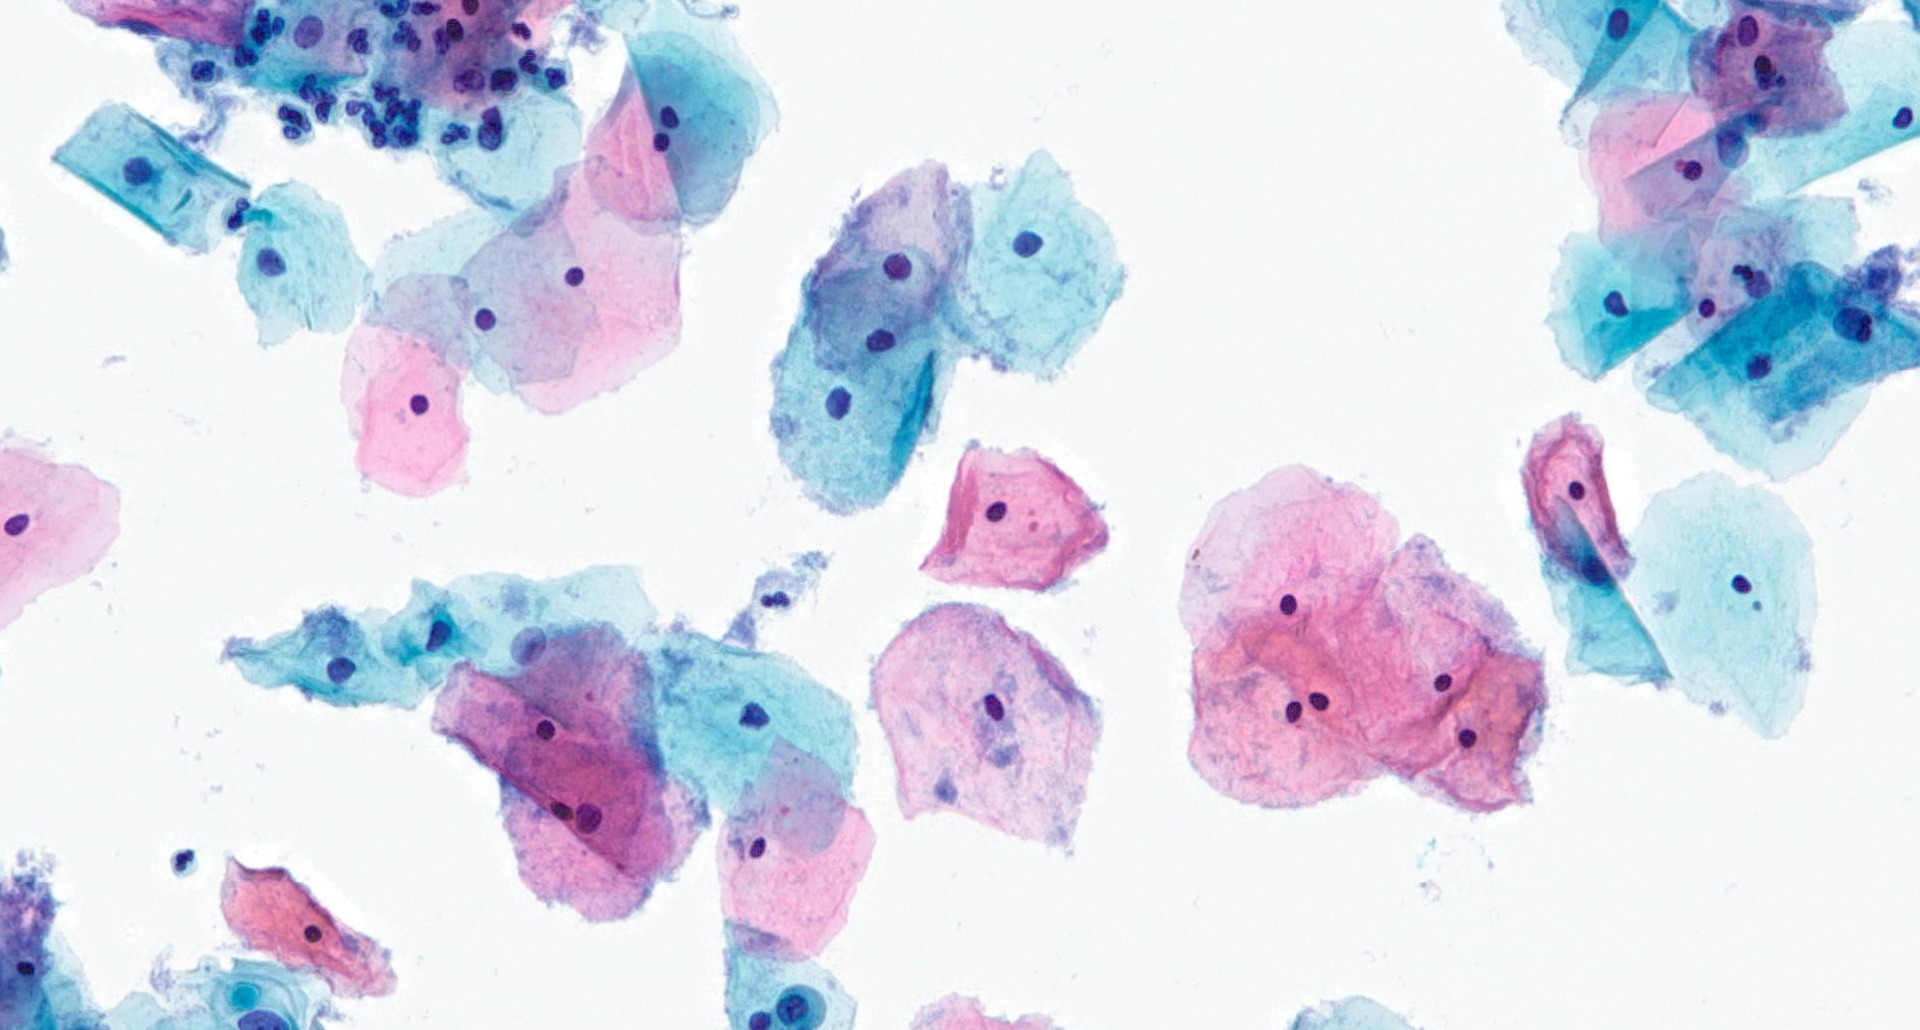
Papanicolaou-stained cervical cytology.
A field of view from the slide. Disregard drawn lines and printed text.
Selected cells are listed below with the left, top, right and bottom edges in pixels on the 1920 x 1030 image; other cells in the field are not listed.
Superficial squamous cell(s) at left=397, top=595, right=900, bottom=985
Superficial squamous cell(s) at left=850, top=426, right=1144, bottom=920
Superficial squamous cell(s) at left=1155, top=410, right=1841, bottom=868